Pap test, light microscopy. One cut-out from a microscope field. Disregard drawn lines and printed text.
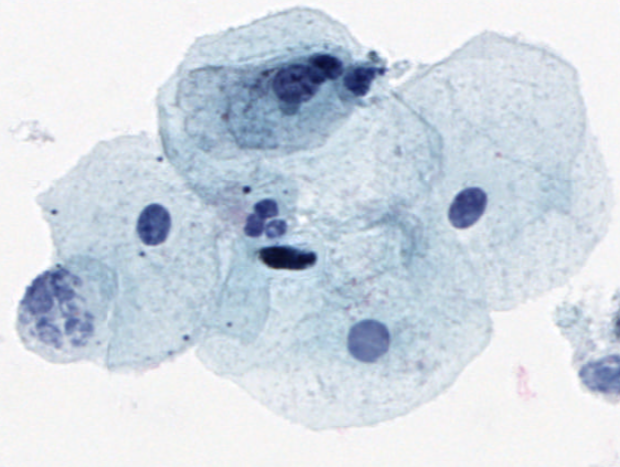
Finding: intermediate squamous cell(s)
Category: normal cellular component